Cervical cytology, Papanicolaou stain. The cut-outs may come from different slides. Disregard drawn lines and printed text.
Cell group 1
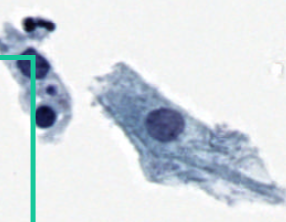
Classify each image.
Gardnerella vaginalis (shift in flora suggestive of bacterial vaginosis). Category: organism.
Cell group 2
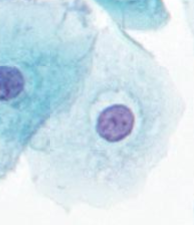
Read as intermediate squamous cell(s).
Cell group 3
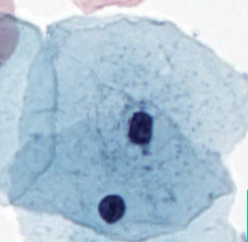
Intermediate squamous cell(s). Category: normal cellular component.